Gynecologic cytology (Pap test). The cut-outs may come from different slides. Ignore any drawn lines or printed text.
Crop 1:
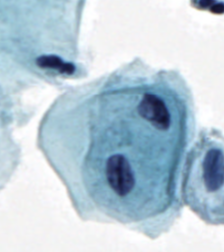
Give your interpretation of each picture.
Seen here: intermediate squamous cell(s) (category: normal cellular component).
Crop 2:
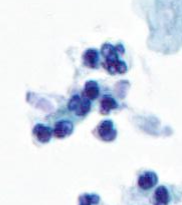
Read as neutrophil(s).
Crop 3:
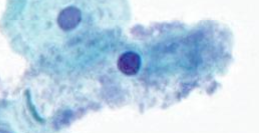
The finding here is Gardnerella vaginalis.
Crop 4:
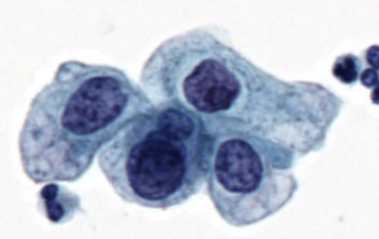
Interpretation: HSIL.
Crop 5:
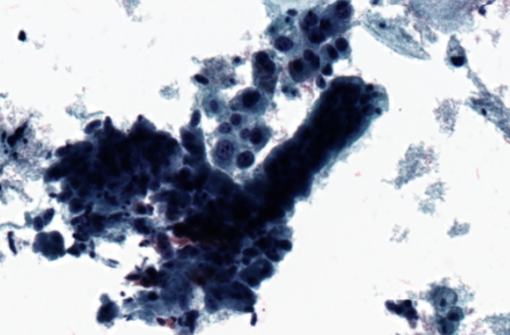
This shows atypical glandular cells, NOS.